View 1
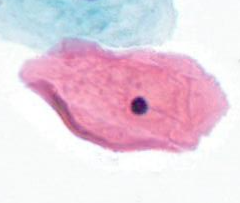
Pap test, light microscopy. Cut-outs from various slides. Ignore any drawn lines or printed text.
{"finding": "superficial squamous cell(s)", "category": "normal cellular component"}
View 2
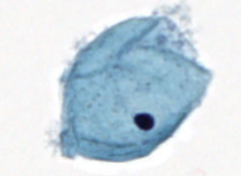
{"finding": "superficial squamous cell(s)", "category": "normal cellular component"}
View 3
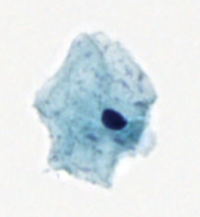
{"finding": "superficial squamous cell(s)", "category": "normal cellular component"}
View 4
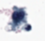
{"finding": "histiocyte(s)"}